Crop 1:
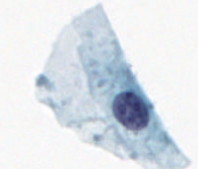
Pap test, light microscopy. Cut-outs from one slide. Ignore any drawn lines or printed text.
Finding: intermediate squamous cell(s)
Category: normal cellular component
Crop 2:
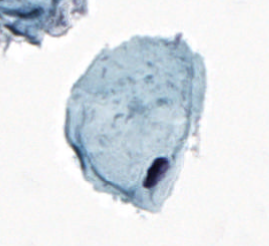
Finding: superficial squamous cell(s)
Category: normal cellular component
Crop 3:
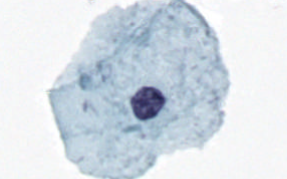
Finding: intermediate squamous cell(s)
Category: normal cellular component
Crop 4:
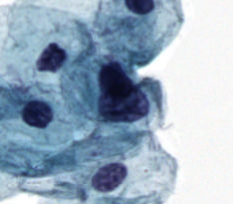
Finding: low-grade squamous intraepithelial lesion (LSIL)
Category: epithelial cell abnormality, squamous
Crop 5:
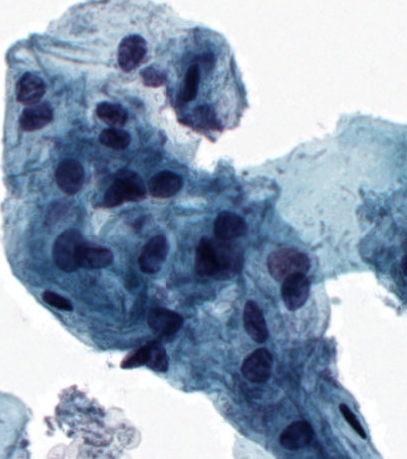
Finding: low-grade squamous intraepithelial lesion (LSIL)
Category: epithelial cell abnormality, squamous